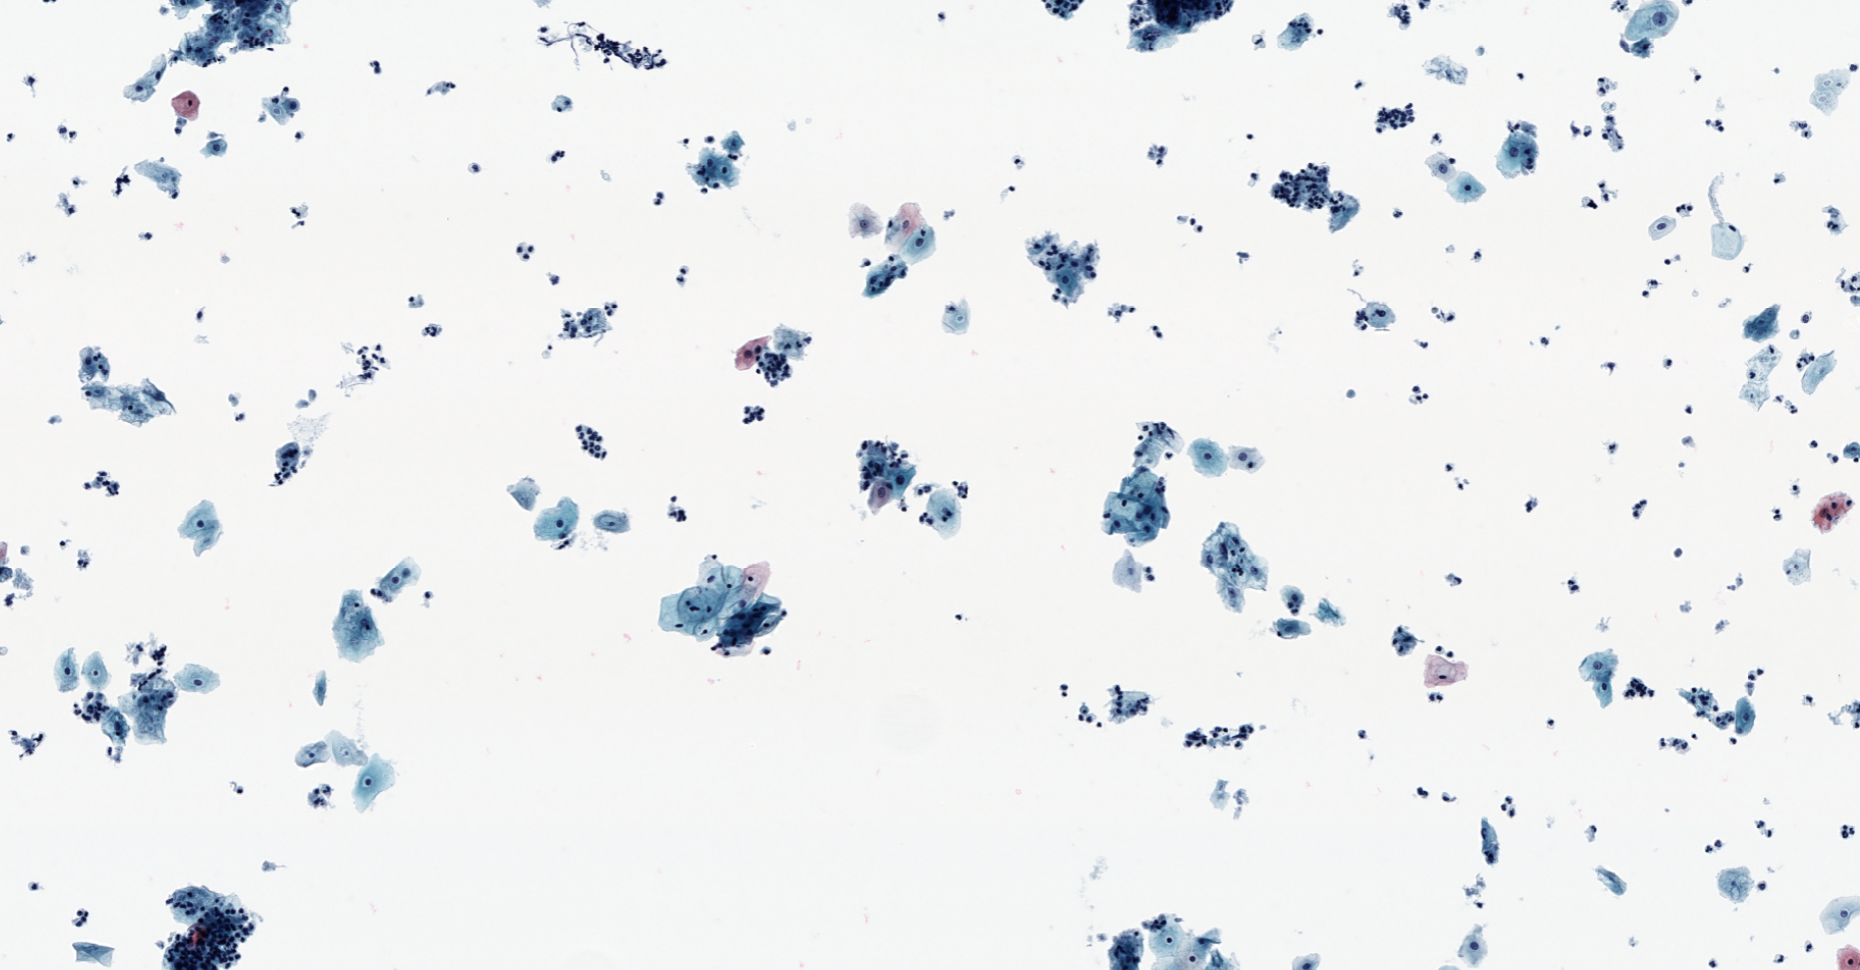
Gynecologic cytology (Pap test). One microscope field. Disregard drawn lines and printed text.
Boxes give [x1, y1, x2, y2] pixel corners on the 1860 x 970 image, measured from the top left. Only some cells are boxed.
Intermediate squamous cell(s) at [848, 447, 937, 519]